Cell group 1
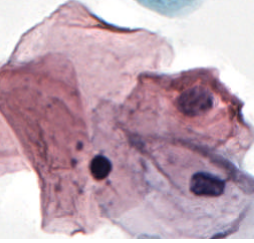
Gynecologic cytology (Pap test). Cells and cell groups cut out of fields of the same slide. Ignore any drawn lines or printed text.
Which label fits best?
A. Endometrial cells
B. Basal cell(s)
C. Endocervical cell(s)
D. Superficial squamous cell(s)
D. Superficial squamous cell(s)
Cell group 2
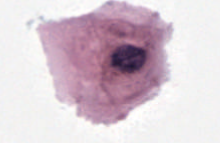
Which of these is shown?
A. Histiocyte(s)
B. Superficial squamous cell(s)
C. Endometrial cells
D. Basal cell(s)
B. Superficial squamous cell(s)